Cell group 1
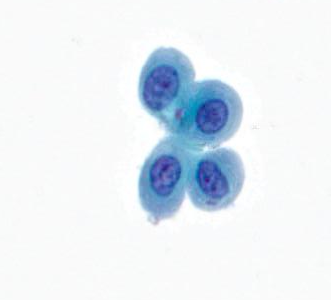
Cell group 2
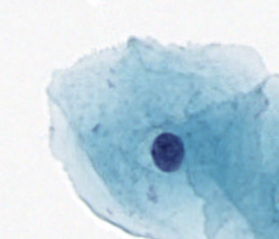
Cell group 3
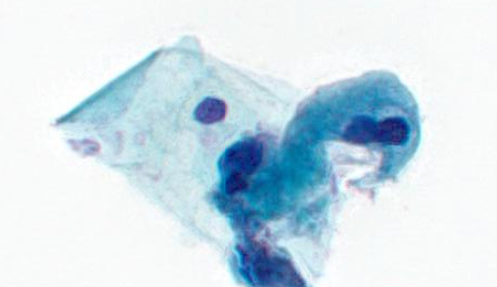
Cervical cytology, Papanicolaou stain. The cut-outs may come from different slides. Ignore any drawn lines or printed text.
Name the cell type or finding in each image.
Cell group 1: squamous metaplasia
Cell group 2: intermediate squamous cell(s)
Cell group 3: intermediate squamous cell(s)